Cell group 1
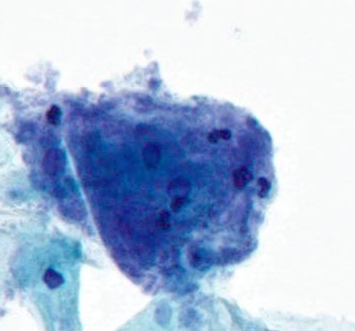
Gynecologic cytology (Pap test).
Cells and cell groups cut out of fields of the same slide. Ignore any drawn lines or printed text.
Shift in flora suggestive of bacterial vaginosis. Category: organism.
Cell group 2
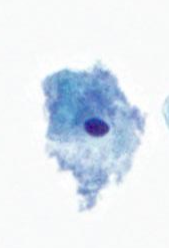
This shows shift in flora suggestive of bacterial vaginosis.
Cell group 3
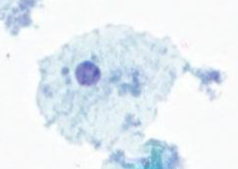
The finding here is shift in flora suggestive of bacterial vaginosis.
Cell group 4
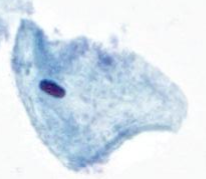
This shows superficial squamous cell(s).
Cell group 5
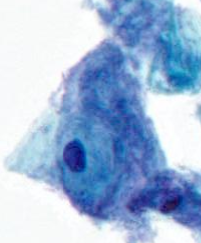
Seen here: shift in flora suggestive of bacterial vaginosis (category: organism).
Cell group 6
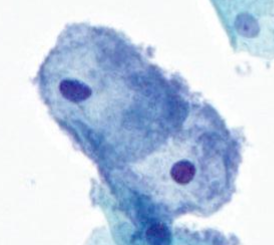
Shift in flora suggestive of bacterial vaginosis.